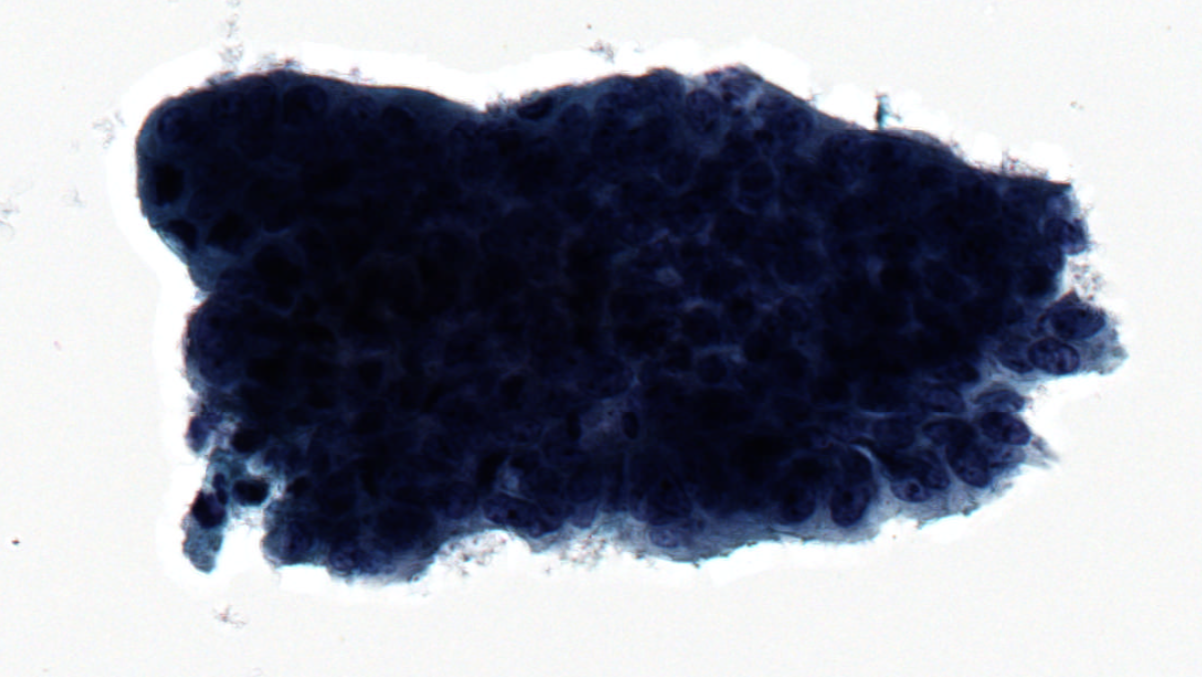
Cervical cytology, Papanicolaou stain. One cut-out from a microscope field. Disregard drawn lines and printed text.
Atypical glandular cells, favor neoplastic (AGC-FN).